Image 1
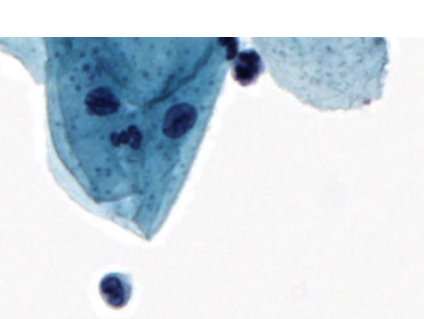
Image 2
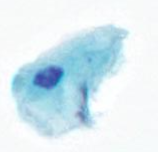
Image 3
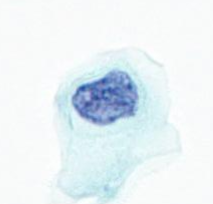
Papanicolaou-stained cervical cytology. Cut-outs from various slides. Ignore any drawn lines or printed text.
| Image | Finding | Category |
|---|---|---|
| 1 | intermediate squamous cell(s) | normal cellular component |
| 2 | intermediate squamous cell(s) | normal cellular component |
| 3 | low-grade squamous intraepithelial lesion (LSIL) | epithelial cell abnormality, squamous |